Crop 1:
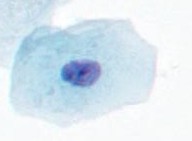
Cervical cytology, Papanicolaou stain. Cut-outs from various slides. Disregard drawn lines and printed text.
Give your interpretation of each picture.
Seen here: intermediate squamous cell(s) (category: normal cellular component).
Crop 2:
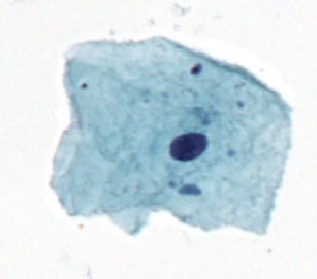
Intermediate squamous cell(s).
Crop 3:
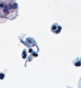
Trichomonas vaginalis. Category: organism.
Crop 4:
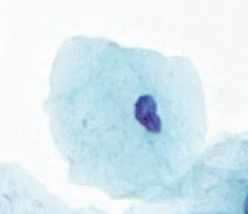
Superficial squamous cell(s). Category: normal cellular component.
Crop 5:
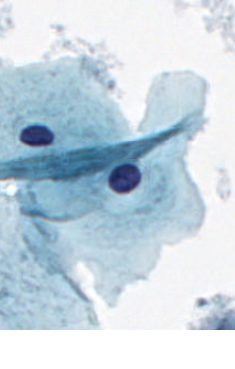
Seen here: intermediate squamous cell(s) (category: normal cellular component).